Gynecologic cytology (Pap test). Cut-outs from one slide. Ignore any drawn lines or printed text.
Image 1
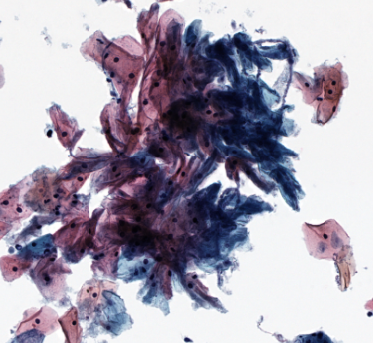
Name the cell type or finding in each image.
This shows Candida spp.
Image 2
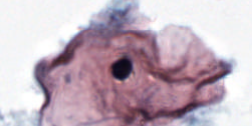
Superficial squamous cell(s).
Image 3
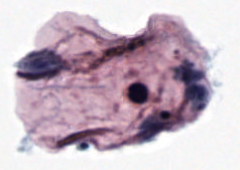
The finding here is superficial squamous cell(s).
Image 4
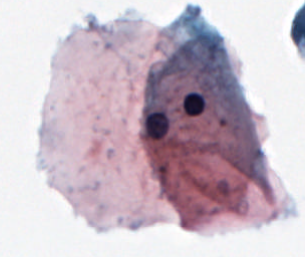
The finding here is superficial squamous cell(s).
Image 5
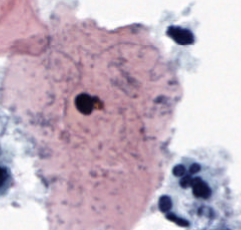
The finding here is superficial squamous cell(s).